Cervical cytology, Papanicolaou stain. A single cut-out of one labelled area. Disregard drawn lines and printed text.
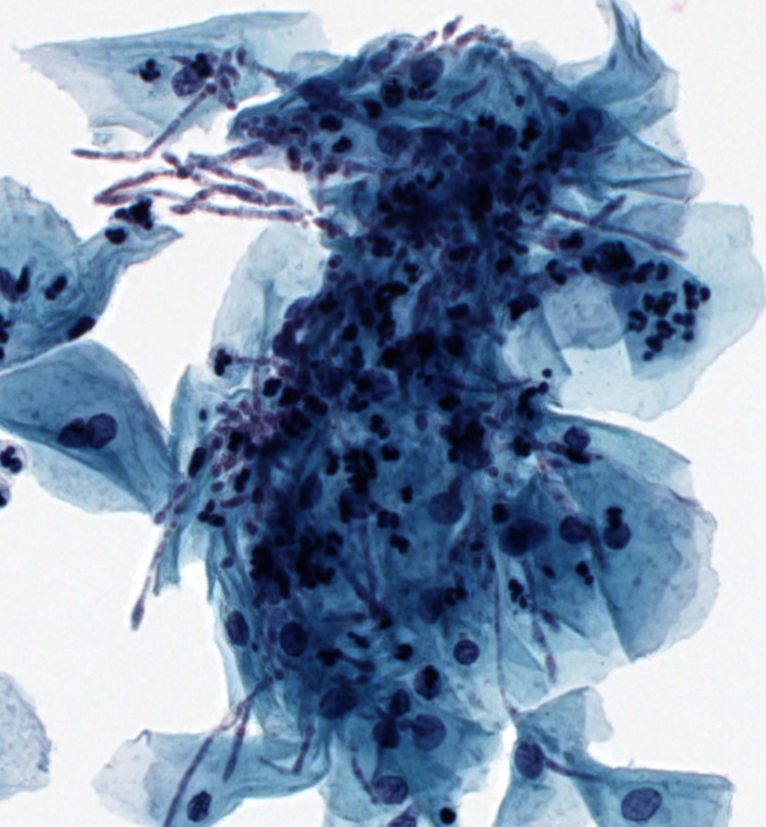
This shows fungal organisms morphologically consistent with Candida spp.